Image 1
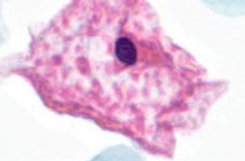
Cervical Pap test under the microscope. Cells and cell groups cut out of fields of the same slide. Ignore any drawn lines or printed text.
Seen here: superficial squamous cell(s) (category: normal cellular component).
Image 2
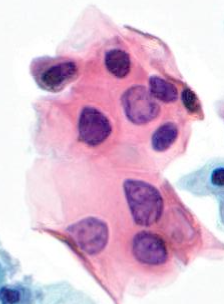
Interpretation: atypical squamous cells, cannot exclude HSIL (ASC-H).
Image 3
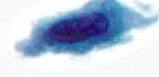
High-grade squamous intraepithelial lesion (HSIL).
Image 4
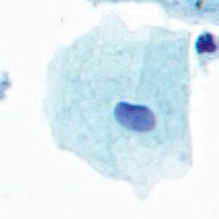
Read as intermediate squamous cell(s).